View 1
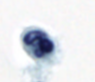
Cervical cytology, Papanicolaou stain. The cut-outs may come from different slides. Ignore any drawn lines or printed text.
This shows neutrophil(s).
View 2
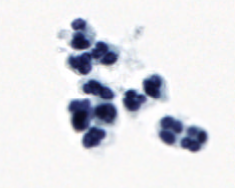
This shows neutrophil(s).
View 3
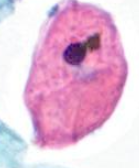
Read as superficial squamous cell(s).
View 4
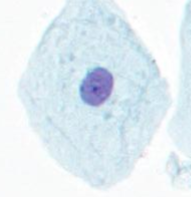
Intermediate squamous cell(s). Category: normal cellular component.
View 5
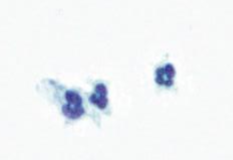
Interpretation: neutrophil(s).